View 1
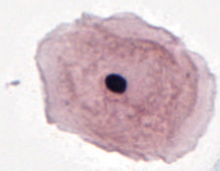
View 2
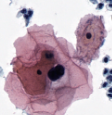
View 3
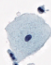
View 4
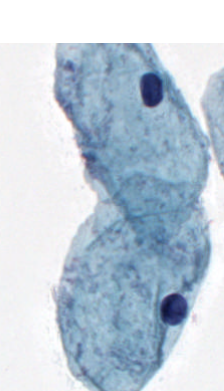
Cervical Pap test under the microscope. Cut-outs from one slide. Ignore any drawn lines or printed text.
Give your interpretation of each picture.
View 1: superficial squamous cell(s)
View 2: LSIL
View 3: intermediate squamous cell(s)
View 4: intermediate squamous cell(s)